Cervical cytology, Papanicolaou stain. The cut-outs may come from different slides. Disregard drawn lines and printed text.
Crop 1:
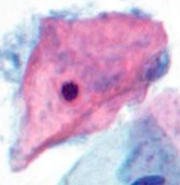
The finding here is superficial squamous cell(s).
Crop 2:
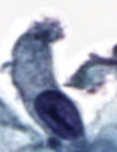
The finding here is endocervical glandular cell(s).
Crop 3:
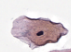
Superficial squamous cell(s).
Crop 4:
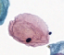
Seen here: superficial squamous cell(s) (category: normal cellular component).
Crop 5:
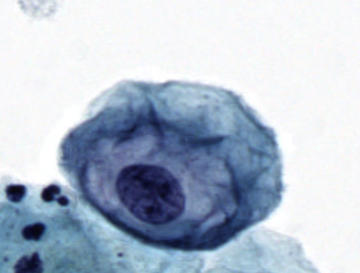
This shows LSIL.